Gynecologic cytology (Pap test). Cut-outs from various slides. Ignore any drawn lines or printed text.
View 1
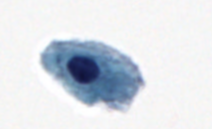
Seen here: squamous metaplasia (category: non-neoplastic finding).
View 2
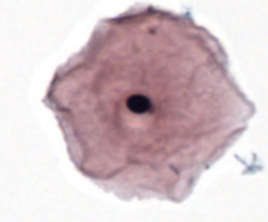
Read as superficial squamous cell(s).
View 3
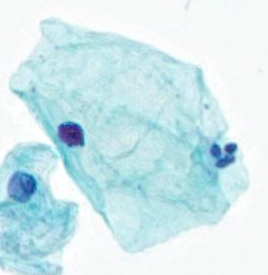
The finding here is ASC-US.
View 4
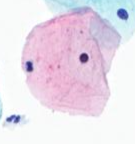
Superficial squamous cell(s).
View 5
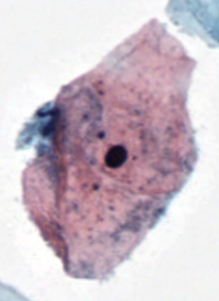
This shows superficial squamous cell(s).